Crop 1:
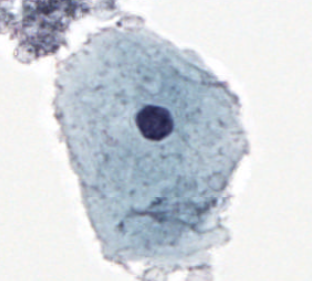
Pap test, light microscopy.
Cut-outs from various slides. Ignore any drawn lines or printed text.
{"finding": "intermediate squamous cell(s)", "category": "normal cellular component"}
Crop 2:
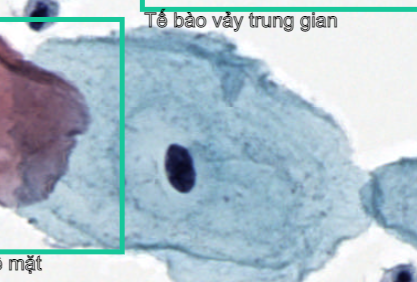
{"finding": "intermediate squamous cell(s)", "category": "normal cellular component"}